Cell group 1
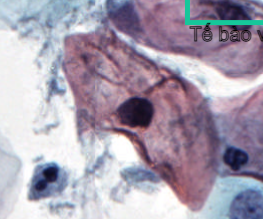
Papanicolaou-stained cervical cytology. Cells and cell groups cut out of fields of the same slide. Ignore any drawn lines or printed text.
{"finding": "superficial squamous cell(s)", "category": "normal cellular component"}
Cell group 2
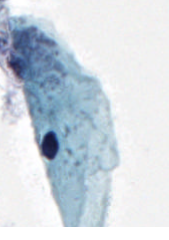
{"finding": "intermediate squamous cell(s)", "category": "normal cellular component"}
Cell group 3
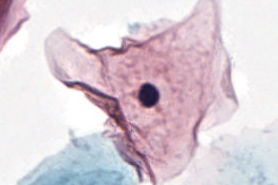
{"finding": "superficial squamous cell(s)", "category": "normal cellular component"}
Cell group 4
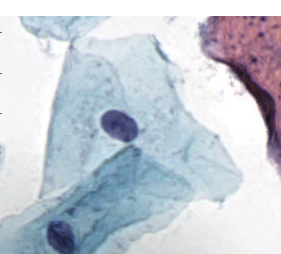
{"finding": "intermediate squamous cell(s)", "category": "normal cellular component"}
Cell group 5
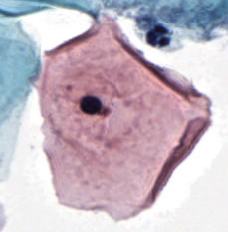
{"finding": "superficial squamous cell(s)", "category": "normal cellular component"}
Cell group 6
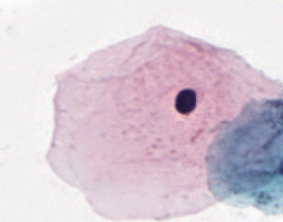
{"finding": "superficial squamous cell(s)", "category": "normal cellular component"}
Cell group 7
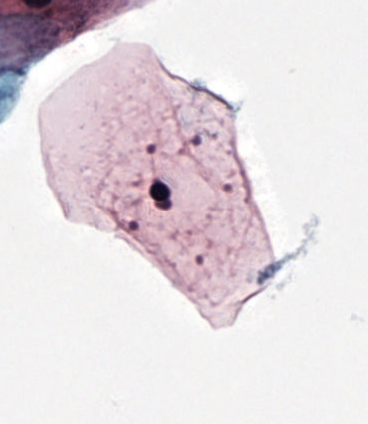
{"finding": "superficial squamous cell(s)", "category": "normal cellular component"}
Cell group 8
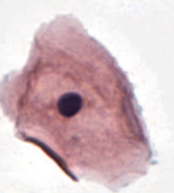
{"finding": "superficial squamous cell(s)", "category": "normal cellular component"}